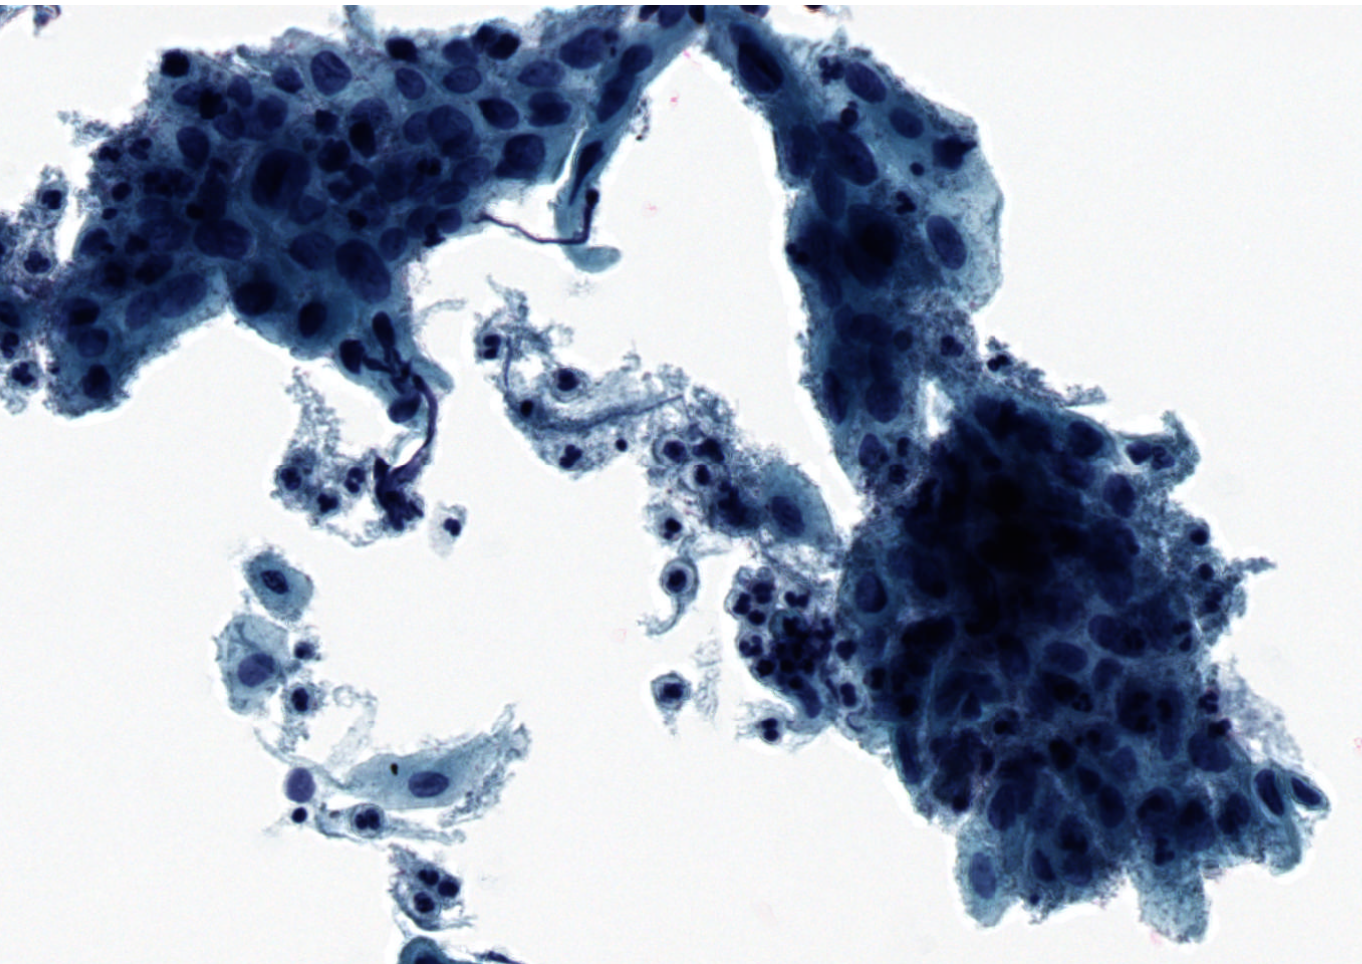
Papanicolaou-stained cervical cytology.
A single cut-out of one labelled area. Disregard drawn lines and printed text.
Read as parabasal cell(s).